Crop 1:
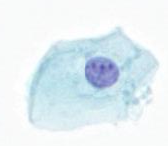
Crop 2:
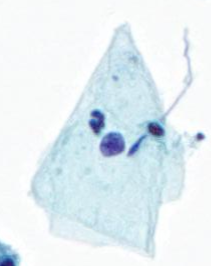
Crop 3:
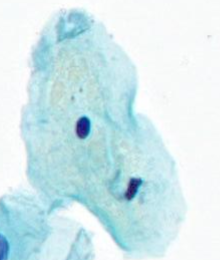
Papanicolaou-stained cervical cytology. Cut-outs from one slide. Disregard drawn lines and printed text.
Crop 1: atypical squamous cells of undetermined significance (ASC-US)
Crop 2: intermediate squamous cell(s)
Crop 3: superficial squamous cell(s)